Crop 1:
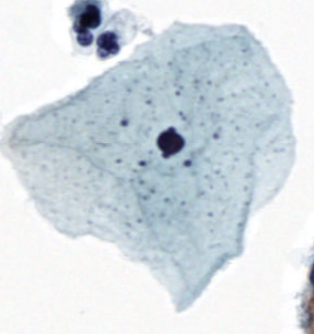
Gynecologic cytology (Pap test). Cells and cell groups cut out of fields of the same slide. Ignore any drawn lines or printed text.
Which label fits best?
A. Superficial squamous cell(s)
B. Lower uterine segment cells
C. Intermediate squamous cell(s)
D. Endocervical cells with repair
A. Superficial squamous cell(s)
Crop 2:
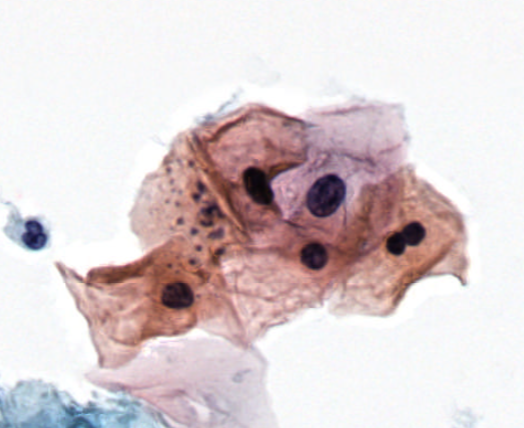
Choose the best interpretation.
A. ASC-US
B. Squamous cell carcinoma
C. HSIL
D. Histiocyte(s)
A. ASC-US
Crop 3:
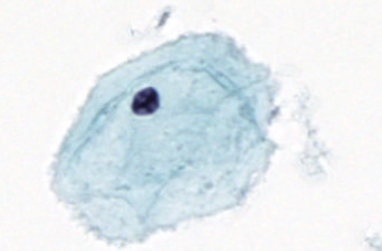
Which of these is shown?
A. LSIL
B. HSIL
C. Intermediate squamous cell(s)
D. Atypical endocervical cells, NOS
C. Intermediate squamous cell(s)